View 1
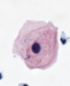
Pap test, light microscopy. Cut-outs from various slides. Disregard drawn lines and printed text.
Seen here: superficial squamous cell(s) (category: normal cellular component).
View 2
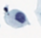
Seen here: ASC-H (category: epithelial cell abnormality, squamous).
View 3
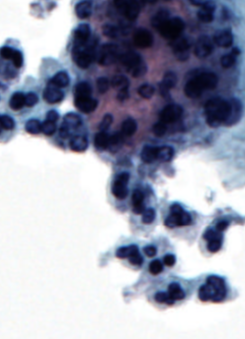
Interpretation: polymorphonuclear neutrophil(s).
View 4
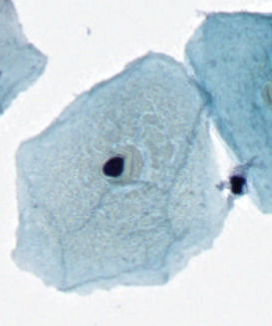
This shows superficial squamous cell(s).
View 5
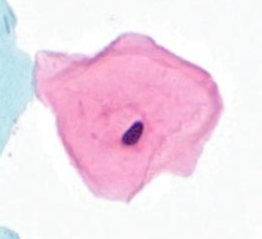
Interpretation: superficial squamous cell(s).
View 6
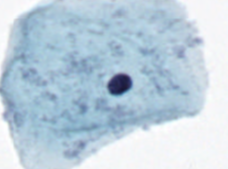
Read as superficial squamous cell(s).
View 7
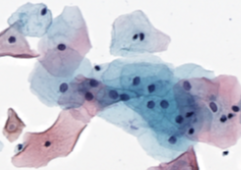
This shows intermediate squamous cell(s).
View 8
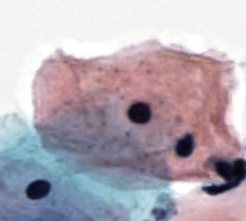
This shows superficial squamous cell(s).